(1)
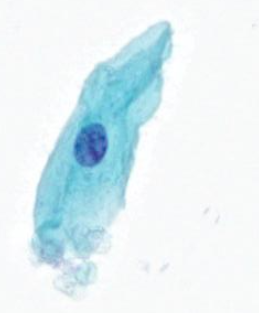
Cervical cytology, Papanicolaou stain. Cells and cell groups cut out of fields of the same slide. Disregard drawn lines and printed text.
Intermediate squamous cell(s). Category: normal cellular component.
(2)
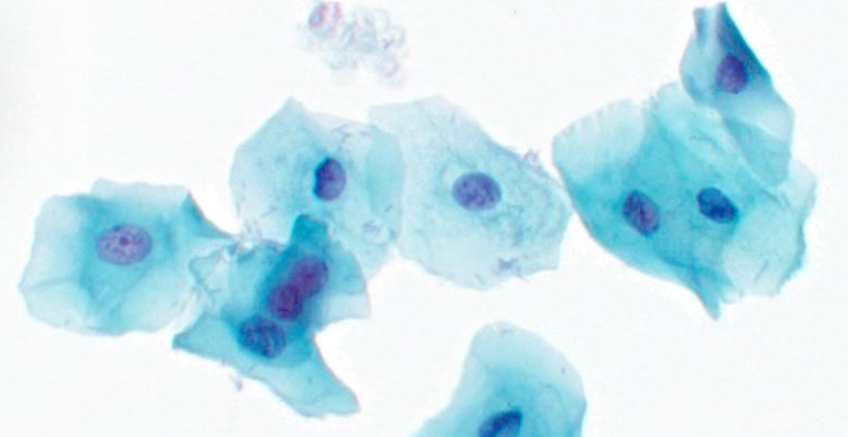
Interpretation: intermediate squamous cell(s).